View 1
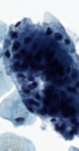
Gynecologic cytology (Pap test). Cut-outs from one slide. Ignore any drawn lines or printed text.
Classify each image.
Endocervical cell(s).
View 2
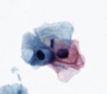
Low-grade squamous intraepithelial lesion (LSIL).
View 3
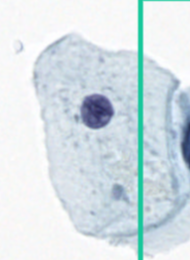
Interpretation: intermediate squamous cell(s).
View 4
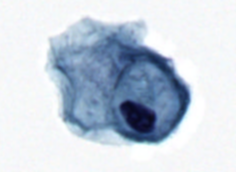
Read as ASC-US.
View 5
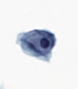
Read as ASC-US.